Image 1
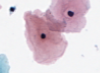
Cervical Pap test under the microscope.
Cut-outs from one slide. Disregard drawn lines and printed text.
Superficial squamous cell(s). Category: normal cellular component.
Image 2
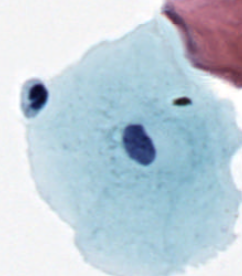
Read as intermediate squamous cell(s).
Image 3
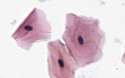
The finding here is superficial squamous cell(s).
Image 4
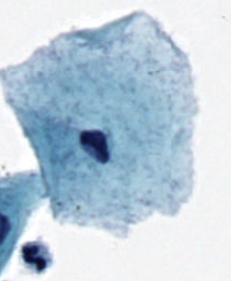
Read as intermediate squamous cell(s).
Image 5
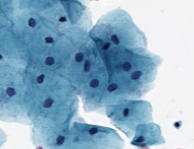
Intermediate squamous cell(s). Category: normal cellular component.